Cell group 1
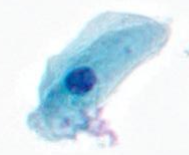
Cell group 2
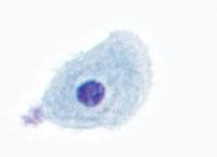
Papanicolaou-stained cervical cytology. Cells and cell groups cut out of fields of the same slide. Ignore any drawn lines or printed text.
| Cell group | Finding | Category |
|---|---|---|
| 1 | intermediate squamous cell(s) | normal cellular component |
| 2 | intermediate squamous cell(s) | normal cellular component |